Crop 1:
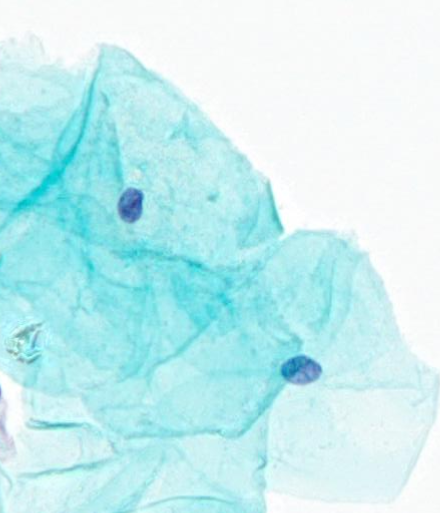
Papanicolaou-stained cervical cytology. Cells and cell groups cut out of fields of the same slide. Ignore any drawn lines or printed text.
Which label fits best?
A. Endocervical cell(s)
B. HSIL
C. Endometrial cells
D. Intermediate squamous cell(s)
D. Intermediate squamous cell(s)
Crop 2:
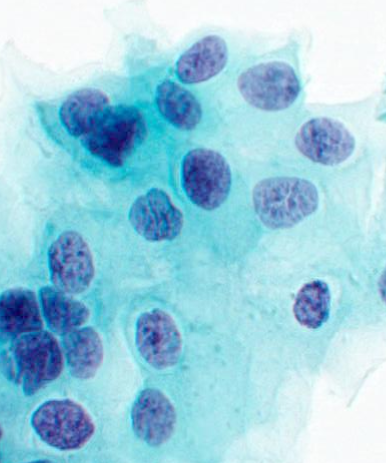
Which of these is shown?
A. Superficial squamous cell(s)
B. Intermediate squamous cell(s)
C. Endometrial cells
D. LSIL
D. LSIL